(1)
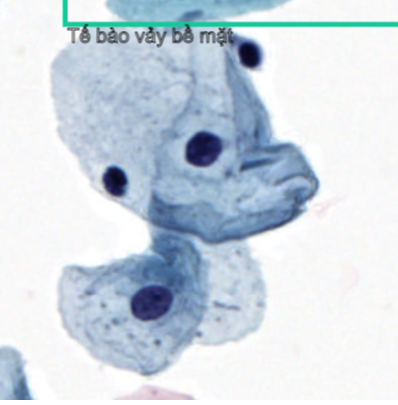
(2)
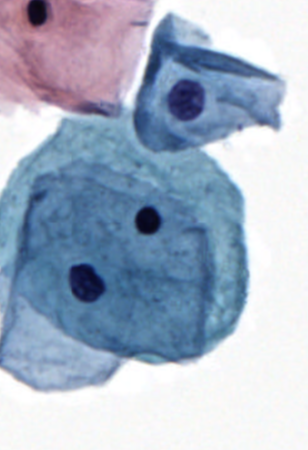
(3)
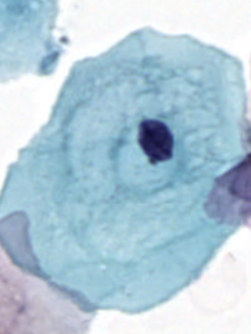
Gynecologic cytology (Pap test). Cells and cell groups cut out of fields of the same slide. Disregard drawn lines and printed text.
Image 1: intermediate squamous cell(s)
Image 2: intermediate squamous cell(s)
Image 3: intermediate squamous cell(s)